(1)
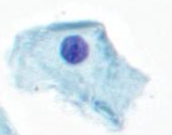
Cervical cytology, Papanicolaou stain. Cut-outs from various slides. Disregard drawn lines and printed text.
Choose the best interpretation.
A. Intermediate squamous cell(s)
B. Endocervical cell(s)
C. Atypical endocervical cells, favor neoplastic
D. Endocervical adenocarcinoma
A. Intermediate squamous cell(s)
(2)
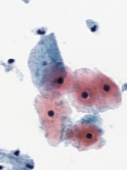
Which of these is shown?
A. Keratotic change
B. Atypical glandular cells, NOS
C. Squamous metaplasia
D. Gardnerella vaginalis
D. Gardnerella vaginalis
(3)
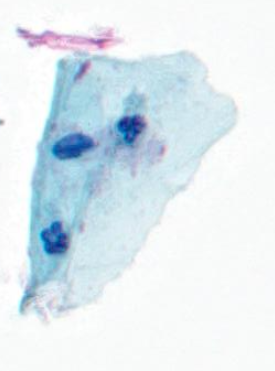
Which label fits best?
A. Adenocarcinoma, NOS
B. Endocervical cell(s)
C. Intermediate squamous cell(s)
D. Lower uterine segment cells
C. Intermediate squamous cell(s)